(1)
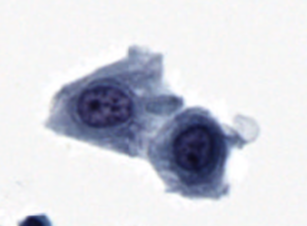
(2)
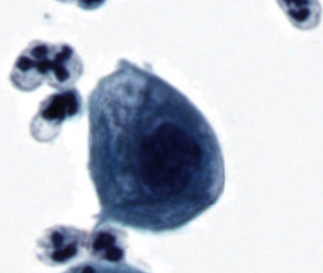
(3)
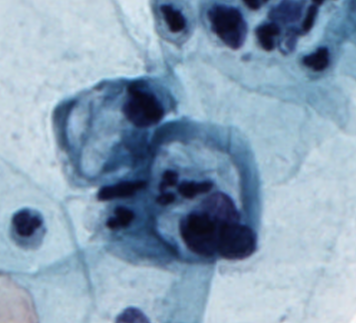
Cervical cytology, Papanicolaou stain.
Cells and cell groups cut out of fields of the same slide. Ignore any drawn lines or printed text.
Image 1: squamous metaplasia
Image 2: parabasal cell(s)
Image 3: LSIL